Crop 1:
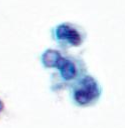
Pap test, light microscopy.
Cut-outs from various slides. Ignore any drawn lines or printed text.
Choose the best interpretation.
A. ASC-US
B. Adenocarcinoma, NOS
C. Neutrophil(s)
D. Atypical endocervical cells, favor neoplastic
C. Neutrophil(s)
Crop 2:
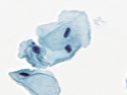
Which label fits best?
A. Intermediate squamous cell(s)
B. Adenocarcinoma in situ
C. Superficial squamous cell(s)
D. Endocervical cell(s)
A. Intermediate squamous cell(s)